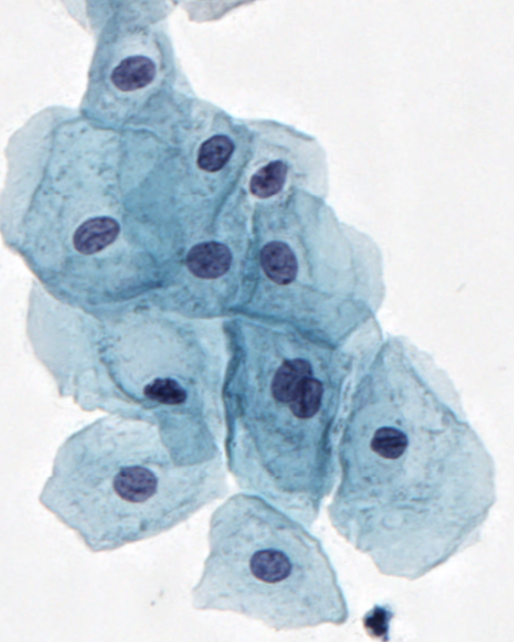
Pap test, light microscopy.
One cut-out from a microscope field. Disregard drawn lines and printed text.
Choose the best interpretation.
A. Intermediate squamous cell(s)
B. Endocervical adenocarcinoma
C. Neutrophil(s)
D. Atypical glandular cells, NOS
A. Intermediate squamous cell(s)